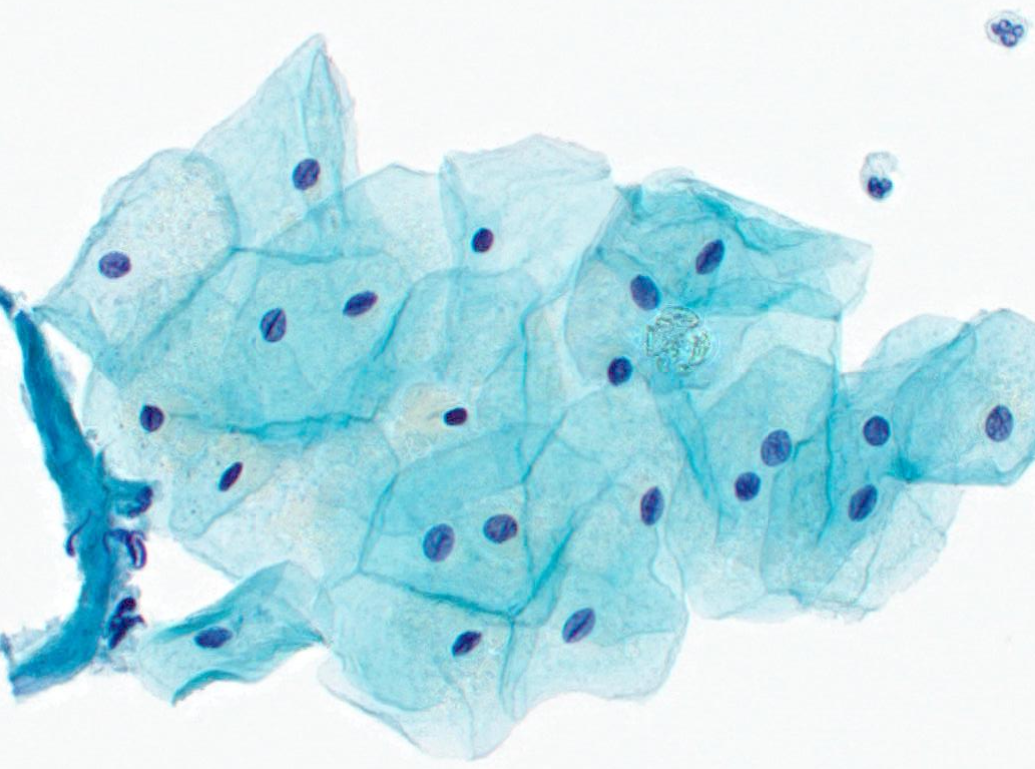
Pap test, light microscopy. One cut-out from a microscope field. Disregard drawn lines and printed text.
Intermediate squamous cell(s).